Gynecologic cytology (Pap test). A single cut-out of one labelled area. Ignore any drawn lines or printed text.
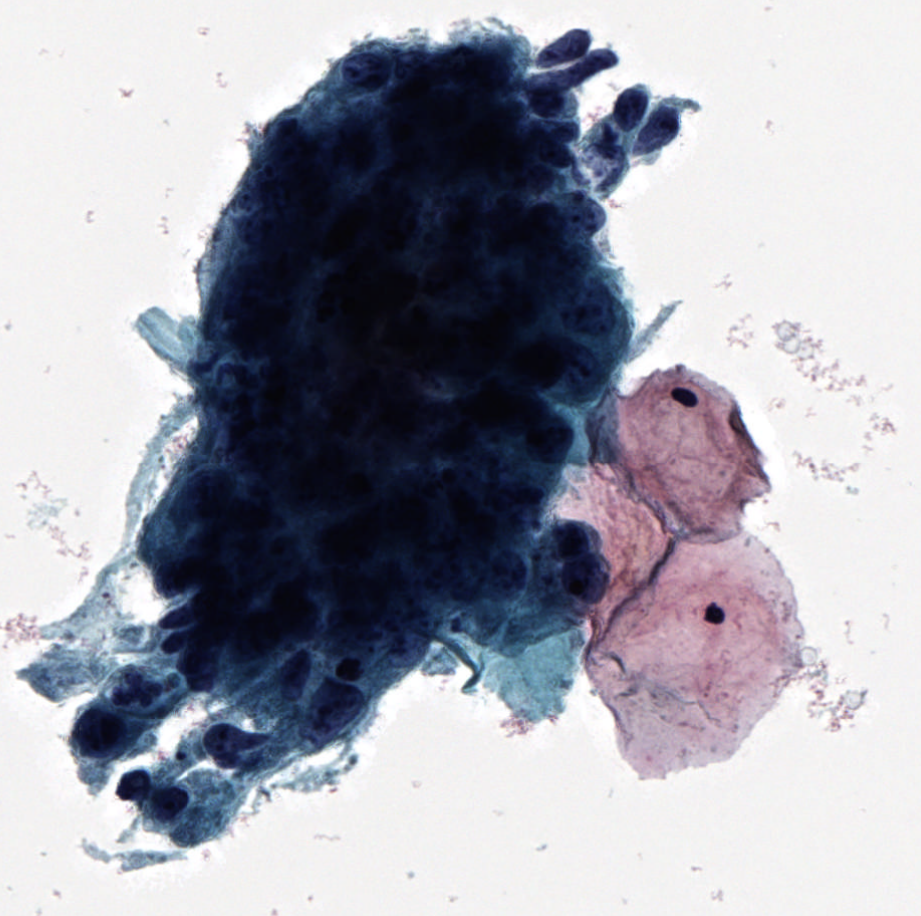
Interpretation: HSIL.